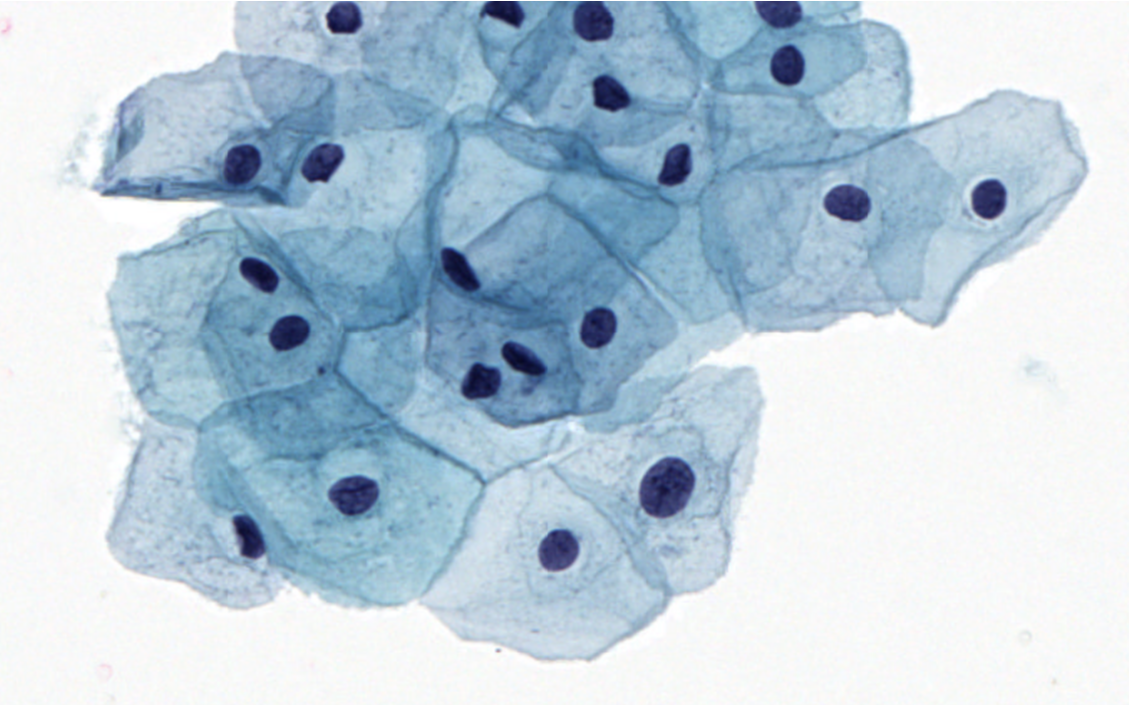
Cervical cytology, Papanicolaou stain.
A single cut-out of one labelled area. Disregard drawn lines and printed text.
Seen here: intermediate squamous cell(s) (category: normal cellular component).